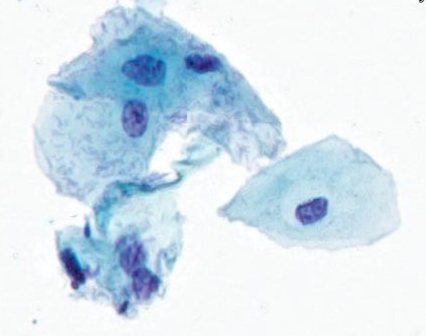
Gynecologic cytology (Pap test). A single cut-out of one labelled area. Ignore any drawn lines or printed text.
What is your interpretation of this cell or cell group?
Seen here: intermediate squamous cell(s) (category: normal cellular component).